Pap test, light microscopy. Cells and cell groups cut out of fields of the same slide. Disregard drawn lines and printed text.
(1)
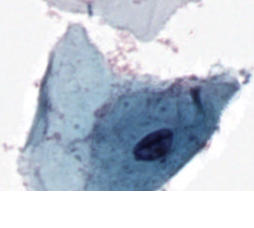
Read as intermediate squamous cell(s).
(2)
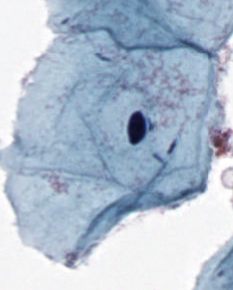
Seen here: intermediate squamous cell(s) (category: normal cellular component).
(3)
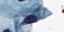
Seen here: endocervical glandular cell(s) (category: normal cellular component).